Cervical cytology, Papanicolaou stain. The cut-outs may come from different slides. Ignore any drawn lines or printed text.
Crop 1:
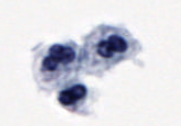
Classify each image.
Neutrophil(s).
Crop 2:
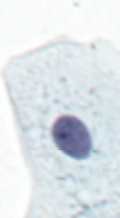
Interpretation: intermediate squamous cell(s).
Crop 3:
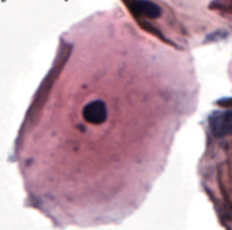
This shows superficial squamous cell(s).
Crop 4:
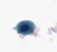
Seen here: basal cell(s) (category: normal cellular component).
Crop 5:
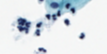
The finding here is neutrophil(s).
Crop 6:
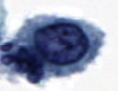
Seen here: ASC-H (category: epithelial cell abnormality, squamous).
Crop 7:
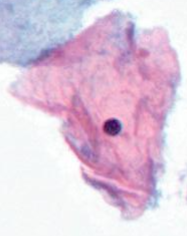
Seen here: superficial squamous cell(s) (category: normal cellular component).
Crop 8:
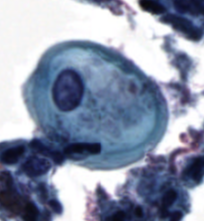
Squamous metaplasia.